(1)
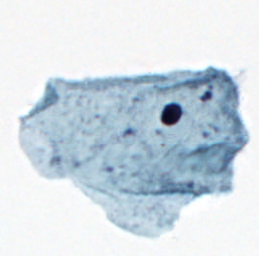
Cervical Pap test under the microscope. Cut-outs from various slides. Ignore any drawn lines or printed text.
Superficial squamous cell(s).
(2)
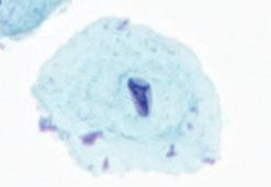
Superficial squamous cell(s).
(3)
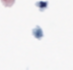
Seen here: Trichomonas vaginalis (category: organism).
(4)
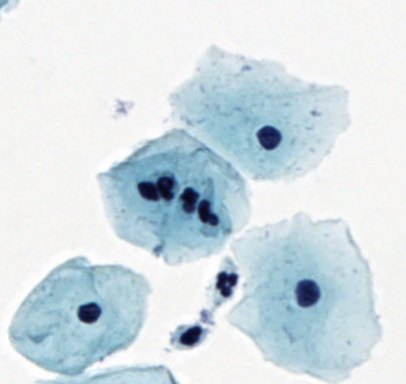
Interpretation: intermediate squamous cell(s).
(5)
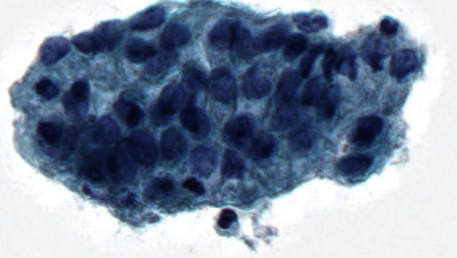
Read as endocervical glandular cell(s).
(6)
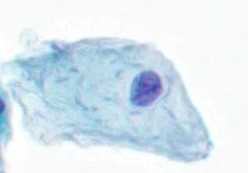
This shows intermediate squamous cell(s).